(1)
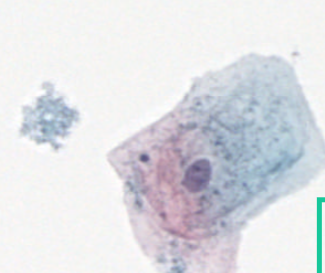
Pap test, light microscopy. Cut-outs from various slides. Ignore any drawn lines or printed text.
Interpretation: intermediate squamous cell(s).
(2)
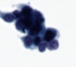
High-grade squamous intraepithelial lesion (HSIL). Category: epithelial cell abnormality, squamous.
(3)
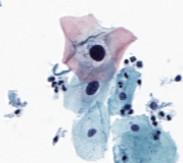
This shows low-grade squamous intraepithelial lesion (LSIL).
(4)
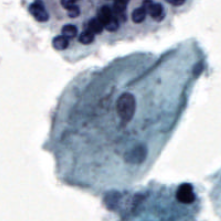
Read as superficial squamous cell(s).
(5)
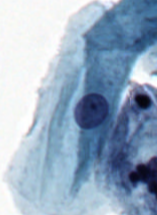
Intermediate squamous cell(s).
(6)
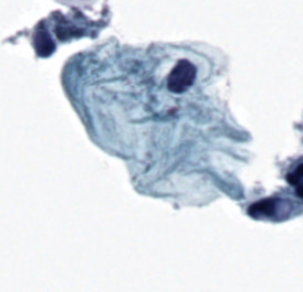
The finding here is intermediate squamous cell(s).
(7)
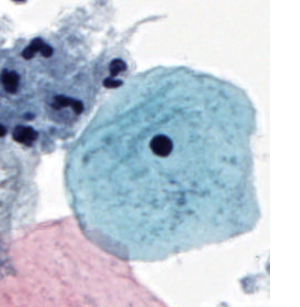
Superficial squamous cell(s).
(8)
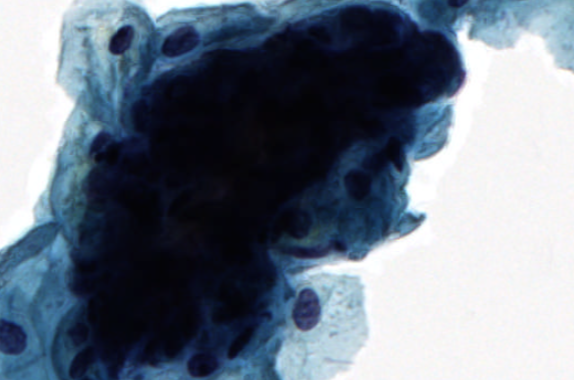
ASC-H. Category: epithelial cell abnormality, squamous.